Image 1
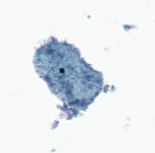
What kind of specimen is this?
Pap test, light microscopy.
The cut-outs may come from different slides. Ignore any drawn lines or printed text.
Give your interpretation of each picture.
Shift in flora suggestive of bacterial vaginosis.
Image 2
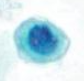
Seen here: ASC-H (category: epithelial cell abnormality, squamous).
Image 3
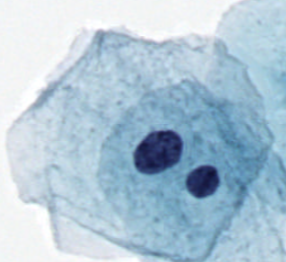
Seen here: intermediate squamous cell(s) (category: normal cellular component).
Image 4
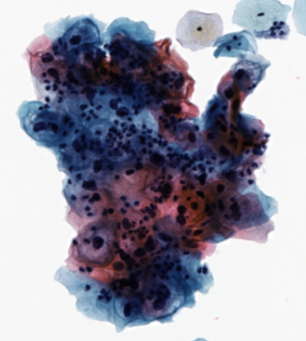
LSIL. Category: epithelial cell abnormality, squamous.
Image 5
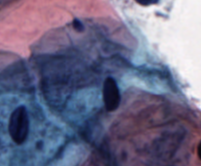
Seen here: intermediate squamous cell(s) (category: normal cellular component).